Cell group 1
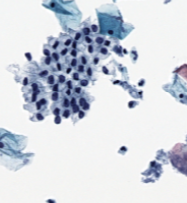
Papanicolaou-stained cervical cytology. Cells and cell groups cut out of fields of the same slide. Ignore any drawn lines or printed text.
Endocervical cell(s). Category: normal cellular component.
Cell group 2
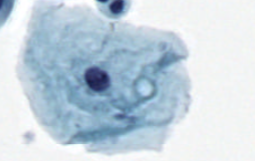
Intermediate squamous cell(s). Category: normal cellular component.